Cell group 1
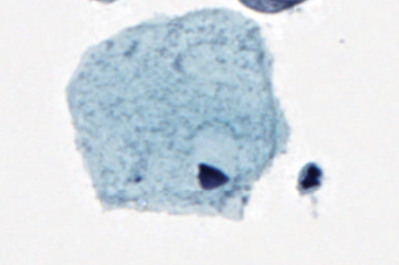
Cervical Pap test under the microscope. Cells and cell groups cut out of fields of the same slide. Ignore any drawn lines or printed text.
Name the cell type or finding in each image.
Seen here: superficial squamous cell(s) (category: normal cellular component).
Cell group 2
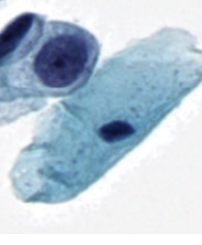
The finding here is intermediate squamous cell(s).
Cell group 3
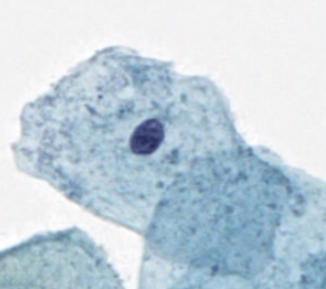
Seen here: intermediate squamous cell(s) (category: normal cellular component).
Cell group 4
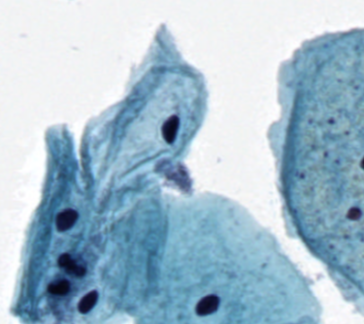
This shows superficial squamous cell(s).
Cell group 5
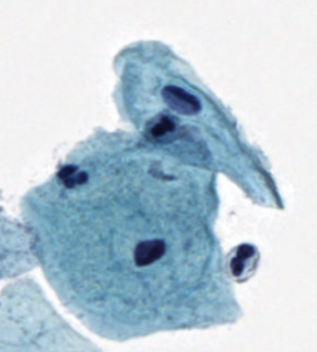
Read as superficial squamous cell(s).
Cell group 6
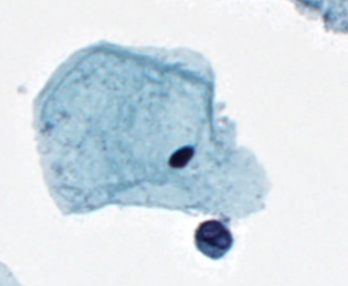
This shows superficial squamous cell(s).
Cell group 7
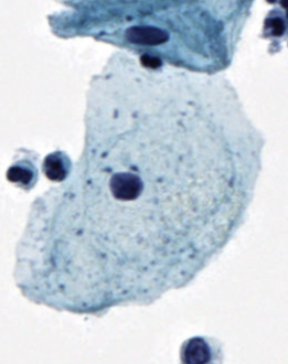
The finding here is superficial squamous cell(s).
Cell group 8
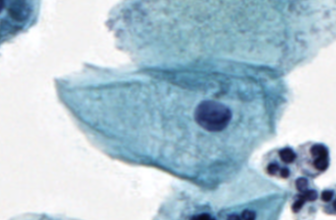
Interpretation: intermediate squamous cell(s).